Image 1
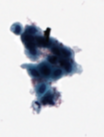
Pap test, light microscopy.
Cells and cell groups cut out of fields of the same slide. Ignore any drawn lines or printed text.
Parabasal cell(s).
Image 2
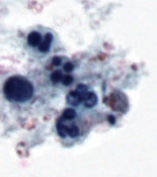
Read as polymorphonuclear neutrophil(s).
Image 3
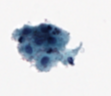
This shows parabasal cell(s).
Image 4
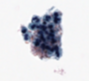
Interpretation: polymorphonuclear neutrophil(s).
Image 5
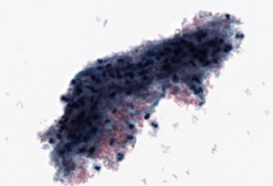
Read as polymorphonuclear neutrophil(s).
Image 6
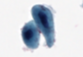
Seen here: parabasal cell(s) (category: normal cellular component).
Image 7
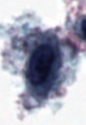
The finding here is histiocyte(s).
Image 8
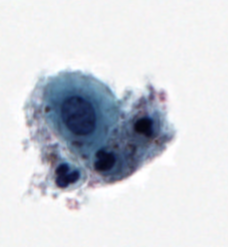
This shows parabasal cell(s).